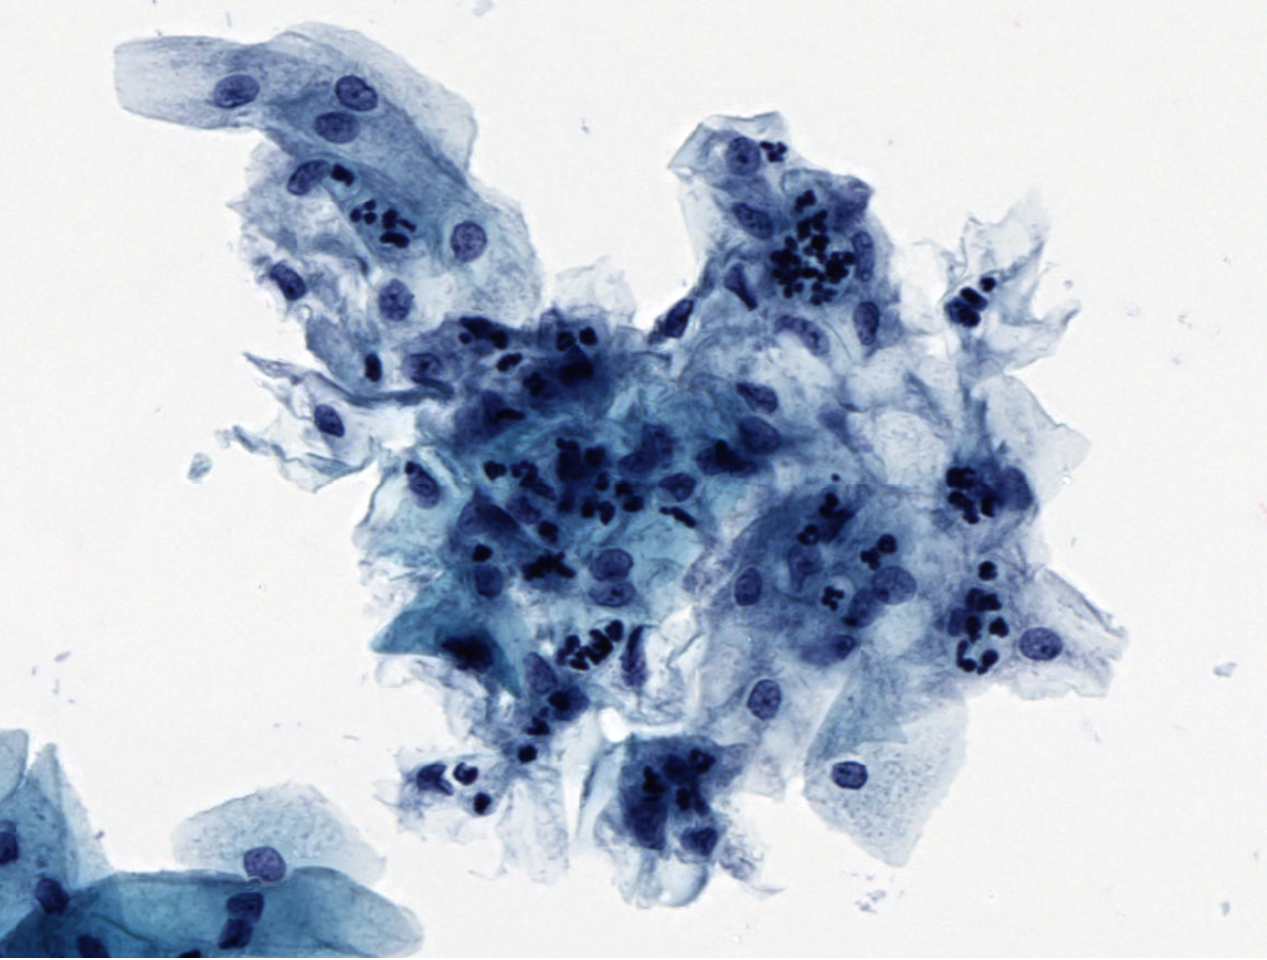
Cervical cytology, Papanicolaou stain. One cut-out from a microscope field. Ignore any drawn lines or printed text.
Intermediate squamous cell(s).